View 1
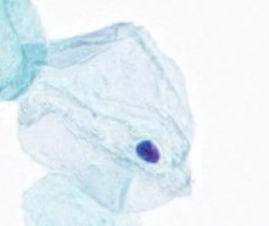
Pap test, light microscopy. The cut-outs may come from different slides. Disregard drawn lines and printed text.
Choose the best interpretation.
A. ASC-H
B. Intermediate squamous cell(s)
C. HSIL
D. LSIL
B. Intermediate squamous cell(s)
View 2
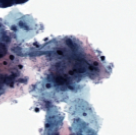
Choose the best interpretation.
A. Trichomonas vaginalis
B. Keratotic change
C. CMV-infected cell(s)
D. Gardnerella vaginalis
D. Gardnerella vaginalis